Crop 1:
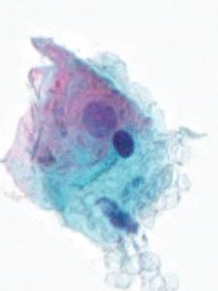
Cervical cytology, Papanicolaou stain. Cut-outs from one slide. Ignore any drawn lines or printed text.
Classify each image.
Atypical squamous cells of undetermined significance (ASC-US). Category: epithelial cell abnormality, squamous.
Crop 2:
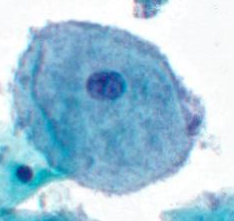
Seen here: Gardnerella vaginalis (shift in flora suggestive of bacterial vaginosis) (category: organism).